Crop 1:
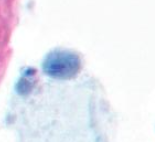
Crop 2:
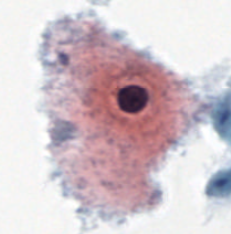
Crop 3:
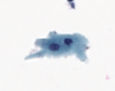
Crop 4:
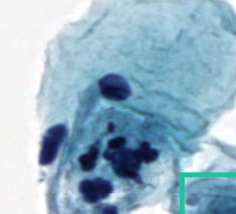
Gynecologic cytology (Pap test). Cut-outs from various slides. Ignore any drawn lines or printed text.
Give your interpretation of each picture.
Crop 1: Trichomonas vaginalis
Crop 2: Gardnerella vaginalis (shift in flora suggestive of bacterial vaginosis)
Crop 3: atypical squamous cells of undetermined significance (ASC-US)
Crop 4: superficial squamous cell(s)